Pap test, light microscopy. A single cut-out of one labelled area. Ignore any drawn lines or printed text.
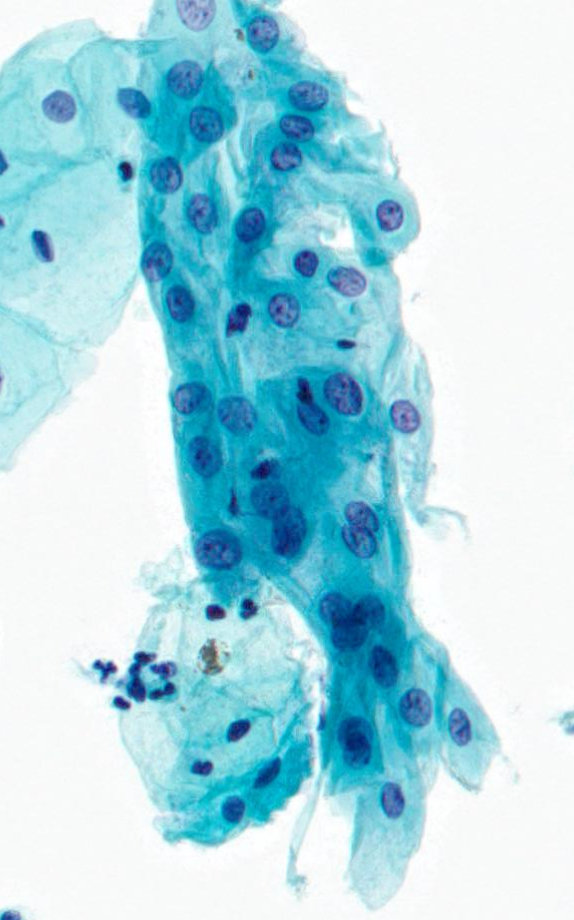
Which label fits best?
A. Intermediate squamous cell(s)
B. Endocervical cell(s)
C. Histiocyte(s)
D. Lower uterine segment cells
A. Intermediate squamous cell(s)